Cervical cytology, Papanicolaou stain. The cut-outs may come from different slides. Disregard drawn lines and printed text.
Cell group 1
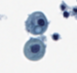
Finding: squamous metaplasia
Category: non-neoplastic finding
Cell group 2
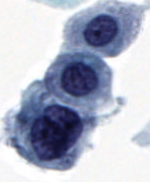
Finding: HSIL
Category: epithelial cell abnormality, squamous